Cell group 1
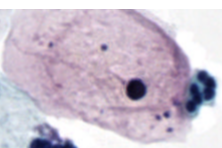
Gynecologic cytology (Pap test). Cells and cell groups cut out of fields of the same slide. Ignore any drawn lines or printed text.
The finding here is superficial squamous cell(s).
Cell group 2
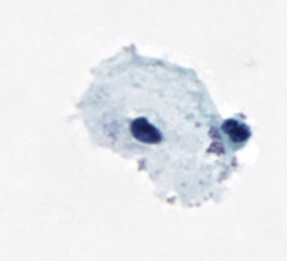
Intermediate squamous cell(s).
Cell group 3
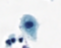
Squamous metaplasia. Category: non-neoplastic finding.
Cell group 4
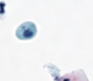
Read as squamous metaplasia.